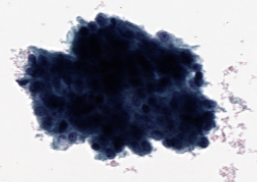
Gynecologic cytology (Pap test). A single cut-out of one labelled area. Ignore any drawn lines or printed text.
Endometrial adenocarcinoma.